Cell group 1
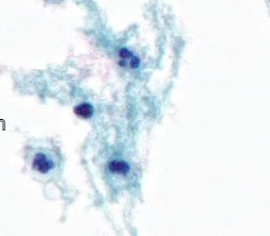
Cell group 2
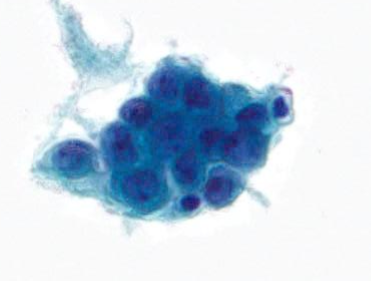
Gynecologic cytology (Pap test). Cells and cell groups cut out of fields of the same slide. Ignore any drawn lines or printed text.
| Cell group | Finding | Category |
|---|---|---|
| 1 | polymorphonuclear neutrophil(s) | - |
| 2 | atypical squamous cells, cannot exclude HSIL (ASC-H) | epithelial cell abnormality, squamous |